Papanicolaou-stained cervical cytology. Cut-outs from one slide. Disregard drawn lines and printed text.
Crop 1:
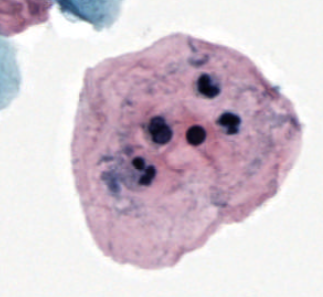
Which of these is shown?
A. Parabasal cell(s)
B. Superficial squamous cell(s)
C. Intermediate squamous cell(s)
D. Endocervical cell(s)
B. Superficial squamous cell(s)
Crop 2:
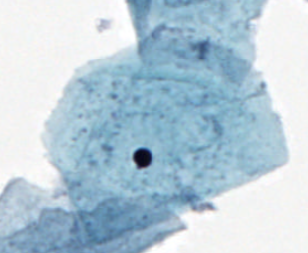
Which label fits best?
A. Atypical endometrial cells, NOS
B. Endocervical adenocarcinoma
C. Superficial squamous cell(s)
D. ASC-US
C. Superficial squamous cell(s)
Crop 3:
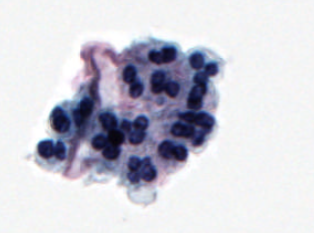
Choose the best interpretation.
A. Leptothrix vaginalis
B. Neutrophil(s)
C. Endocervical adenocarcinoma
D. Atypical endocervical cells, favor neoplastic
B. Neutrophil(s)